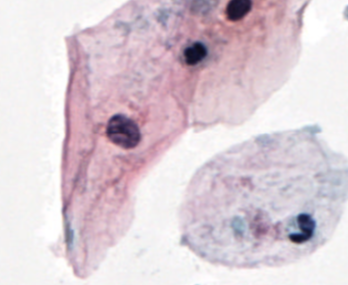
Papanicolaou-stained cervical cytology.
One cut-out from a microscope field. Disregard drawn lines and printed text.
Superficial squamous cell(s). Category: normal cellular component.